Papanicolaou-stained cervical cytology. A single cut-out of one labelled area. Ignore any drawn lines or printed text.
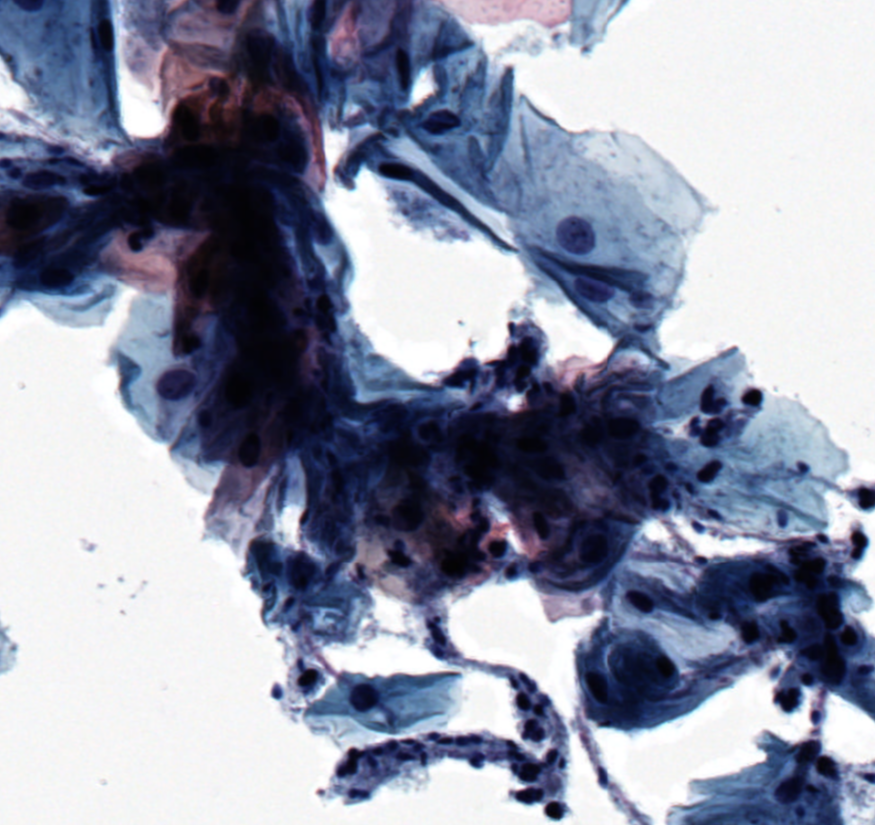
Gardnerella vaginalis (shift in flora suggestive of bacterial vaginosis). Category: organism.